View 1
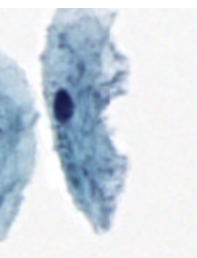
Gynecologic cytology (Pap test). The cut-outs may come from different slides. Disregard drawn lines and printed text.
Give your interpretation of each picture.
Superficial squamous cell(s).
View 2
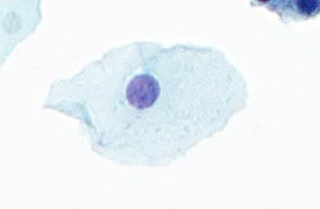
This shows intermediate squamous cell(s).
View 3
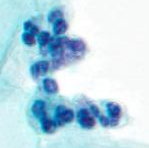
Polymorphonuclear neutrophil(s).
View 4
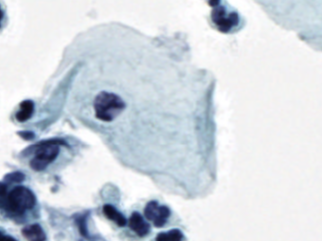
The finding here is intermediate squamous cell(s).